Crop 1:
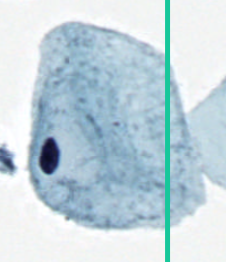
Pap test, light microscopy.
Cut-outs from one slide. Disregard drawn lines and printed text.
Read as intermediate squamous cell(s).
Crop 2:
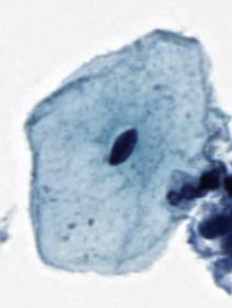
This shows intermediate squamous cell(s).
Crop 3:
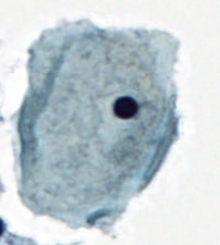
Seen here: intermediate squamous cell(s) (category: normal cellular component).
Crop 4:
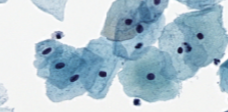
Intermediate squamous cell(s).
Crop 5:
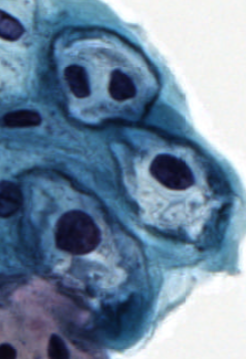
Low-grade squamous intraepithelial lesion (LSIL). Category: epithelial cell abnormality, squamous.